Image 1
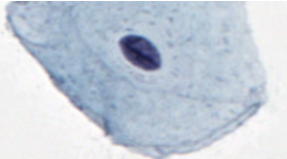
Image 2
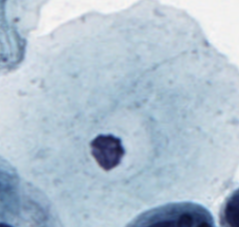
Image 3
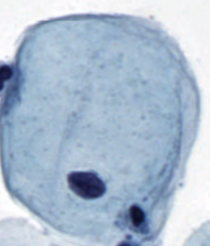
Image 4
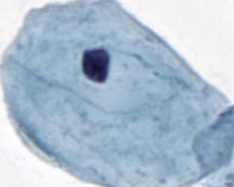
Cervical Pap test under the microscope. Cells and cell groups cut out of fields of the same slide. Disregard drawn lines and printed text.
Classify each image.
Image 1: intermediate squamous cell(s)
Image 2: intermediate squamous cell(s)
Image 3: superficial squamous cell(s)
Image 4: intermediate squamous cell(s)